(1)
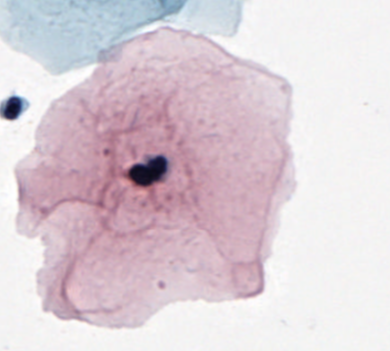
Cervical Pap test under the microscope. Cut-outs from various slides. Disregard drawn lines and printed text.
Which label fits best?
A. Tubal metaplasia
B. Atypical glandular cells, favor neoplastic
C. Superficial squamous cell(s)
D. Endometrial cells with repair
C. Superficial squamous cell(s)
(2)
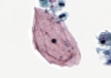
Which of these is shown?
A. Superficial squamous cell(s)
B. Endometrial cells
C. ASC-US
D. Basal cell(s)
A. Superficial squamous cell(s)
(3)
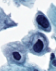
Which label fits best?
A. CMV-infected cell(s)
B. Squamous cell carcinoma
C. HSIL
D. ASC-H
C. HSIL